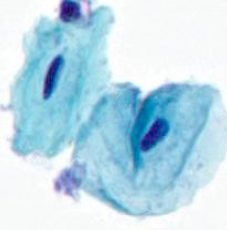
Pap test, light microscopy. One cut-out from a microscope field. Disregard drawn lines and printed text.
Interpretation: superficial squamous cell(s).